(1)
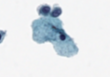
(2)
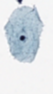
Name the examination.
Papanicolaou-stained cervical cytology.
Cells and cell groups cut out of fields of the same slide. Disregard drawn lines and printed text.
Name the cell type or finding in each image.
Image 1: intermediate squamous cell(s)
Image 2: superficial squamous cell(s)